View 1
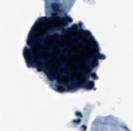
Gynecologic cytology (Pap test).
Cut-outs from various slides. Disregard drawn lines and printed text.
Finding: endocervical cell(s)
Category: normal cellular component
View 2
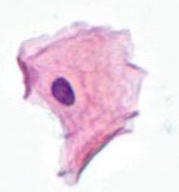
Finding: superficial squamous cell(s)
Category: normal cellular component
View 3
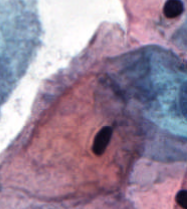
Finding: superficial squamous cell(s)
Category: normal cellular component